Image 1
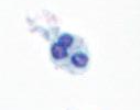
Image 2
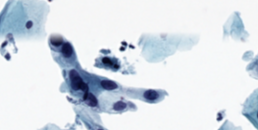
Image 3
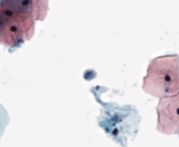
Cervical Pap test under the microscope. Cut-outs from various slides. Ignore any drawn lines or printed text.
{"image_1": "neutrophil(s)", "image_2": "ASC-H", "image_3": "Trichomonas vaginalis"}